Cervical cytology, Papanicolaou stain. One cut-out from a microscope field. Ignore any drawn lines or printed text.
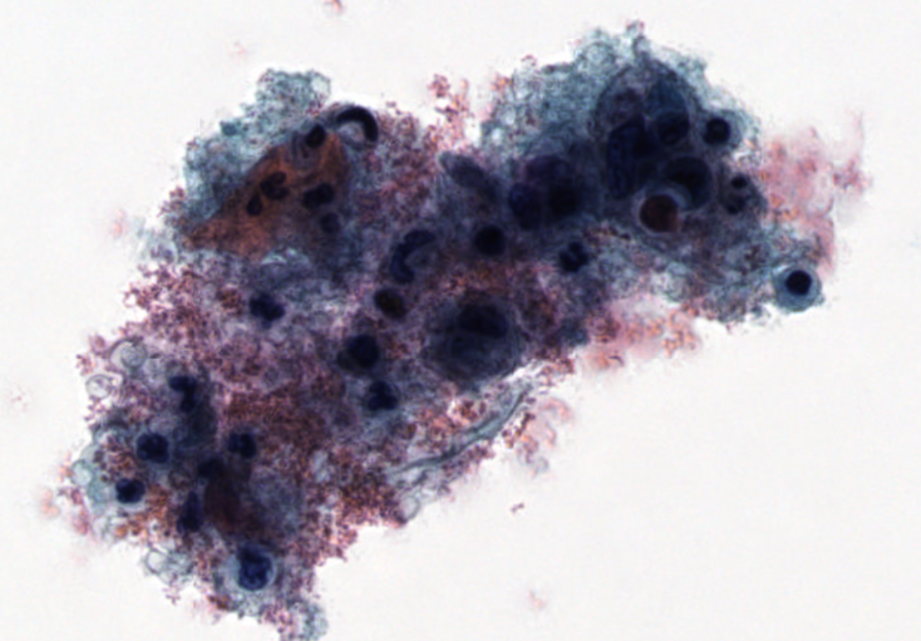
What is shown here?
Interpretation: squamous cell carcinoma.